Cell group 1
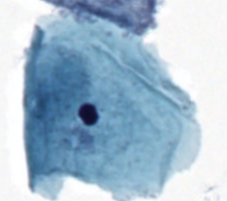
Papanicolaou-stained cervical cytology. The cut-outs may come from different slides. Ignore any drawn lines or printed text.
Read as intermediate squamous cell(s).
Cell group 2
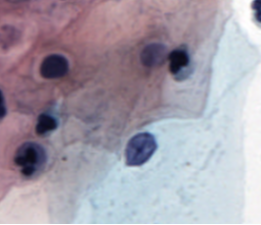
This shows intermediate squamous cell(s).
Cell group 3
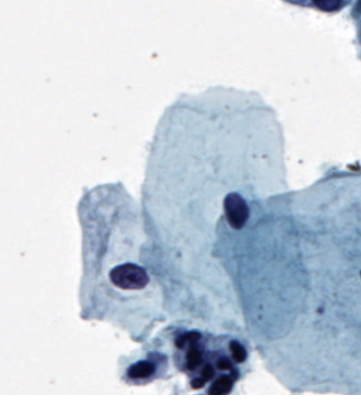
This shows intermediate squamous cell(s).
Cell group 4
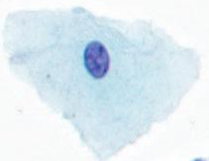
Interpretation: intermediate squamous cell(s).
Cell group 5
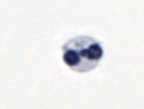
The finding here is neutrophil(s).
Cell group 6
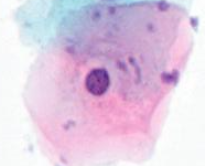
Seen here: superficial squamous cell(s) (category: normal cellular component).